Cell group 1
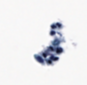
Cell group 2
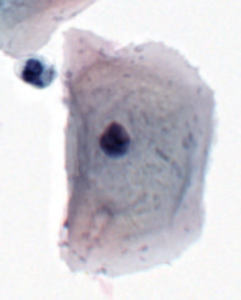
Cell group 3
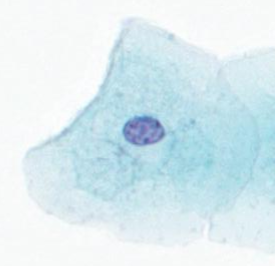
Papanicolaou-stained cervical cytology.
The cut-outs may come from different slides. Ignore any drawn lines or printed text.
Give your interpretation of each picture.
Cell group 1: neutrophil(s)
Cell group 2: superficial squamous cell(s)
Cell group 3: intermediate squamous cell(s)